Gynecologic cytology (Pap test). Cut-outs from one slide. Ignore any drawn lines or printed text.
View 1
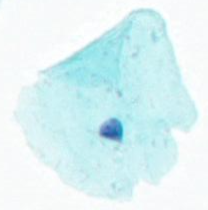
The finding here is superficial squamous cell(s).
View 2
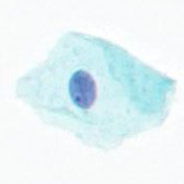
Interpretation: intermediate squamous cell(s).
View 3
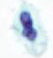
The finding here is neutrophil(s).
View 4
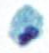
This shows neutrophil(s).
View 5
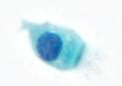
Tubal metaplasia. Category: non-neoplastic finding.
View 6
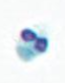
This shows neutrophil(s).
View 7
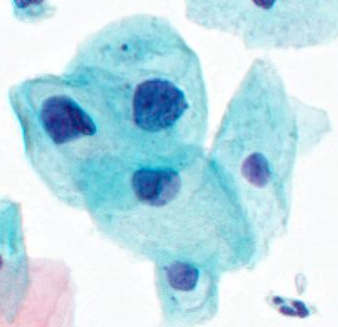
The finding here is low-grade squamous intraepithelial lesion (LSIL).
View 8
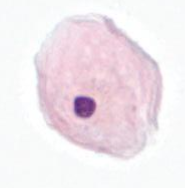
Read as superficial squamous cell(s).